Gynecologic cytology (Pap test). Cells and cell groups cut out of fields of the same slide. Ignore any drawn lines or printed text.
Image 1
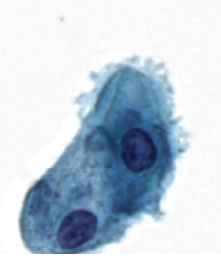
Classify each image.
Interpretation: squamous metaplasia.
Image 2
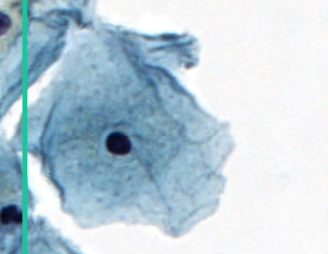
Superficial squamous cell(s). Category: normal cellular component.
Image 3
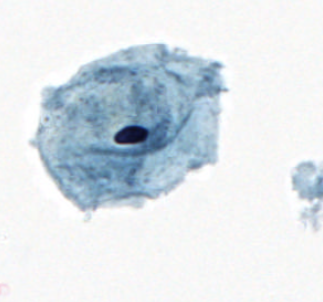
This shows intermediate squamous cell(s).
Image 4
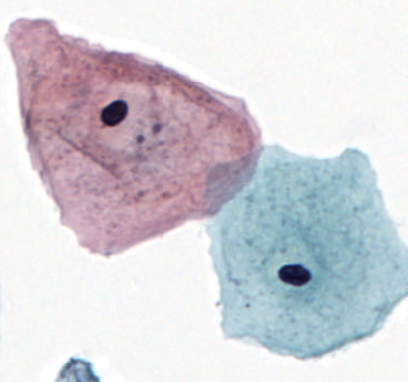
Superficial squamous cell(s).